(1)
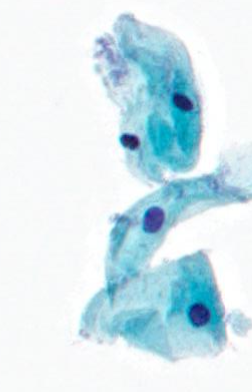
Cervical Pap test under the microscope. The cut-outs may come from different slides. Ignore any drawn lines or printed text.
Gardnerella vaginalis (shift in flora suggestive of bacterial vaginosis).
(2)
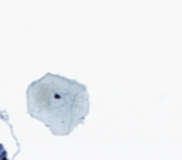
Superficial squamous cell(s).
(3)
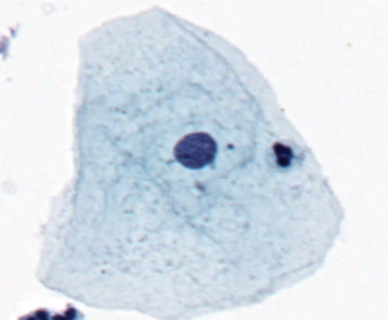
Read as intermediate squamous cell(s).
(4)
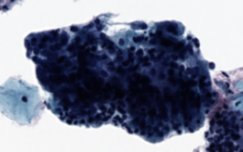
Interpretation: endocervical cell(s).